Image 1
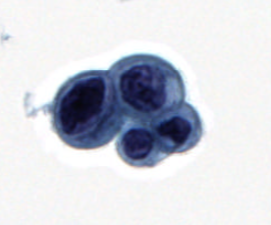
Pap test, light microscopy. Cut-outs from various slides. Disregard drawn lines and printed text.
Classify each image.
Read as atypical squamous cells, cannot exclude HSIL (ASC-H).
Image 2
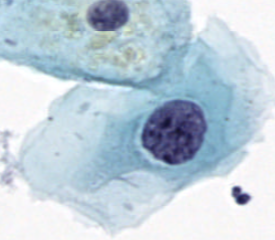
Interpretation: low-grade squamous intraepithelial lesion (LSIL).
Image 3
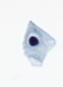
ASC-US. Category: epithelial cell abnormality, squamous.
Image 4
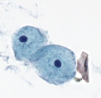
Interpretation: intermediate squamous cell(s).
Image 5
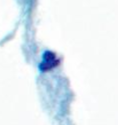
Interpretation: neutrophil(s).